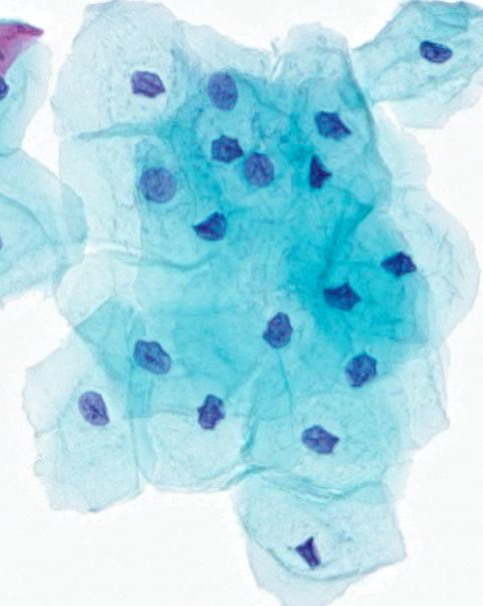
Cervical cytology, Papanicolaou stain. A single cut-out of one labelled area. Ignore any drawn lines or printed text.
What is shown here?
Read as intermediate squamous cell(s).